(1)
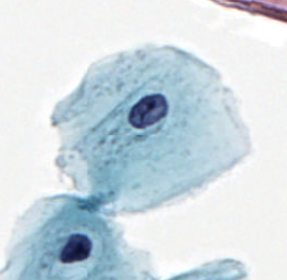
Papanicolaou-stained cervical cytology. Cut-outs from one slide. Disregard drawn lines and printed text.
{"finding": "intermediate squamous cell(s)", "category": "normal cellular component"}
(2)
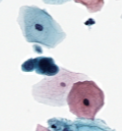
{"finding": "squamous metaplasia", "category": "non-neoplastic finding"}
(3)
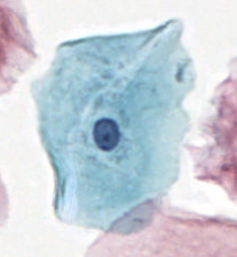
{"finding": "intermediate squamous cell(s)", "category": "normal cellular component"}